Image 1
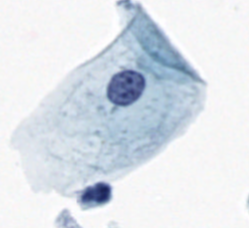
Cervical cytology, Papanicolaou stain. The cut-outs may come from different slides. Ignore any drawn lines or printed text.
{"finding": "intermediate squamous cell(s)", "category": "normal cellular component"}
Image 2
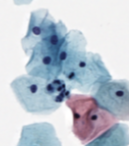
{"finding": "intermediate squamous cell(s)", "category": "normal cellular component"}
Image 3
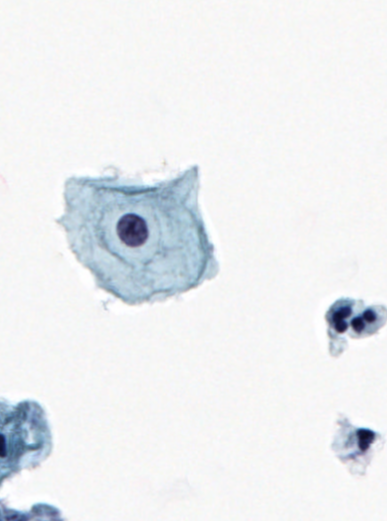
{"finding": "intermediate squamous cell(s)", "category": "normal cellular component"}
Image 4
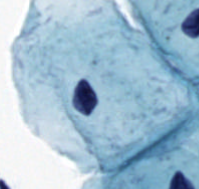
{"finding": "superficial squamous cell(s)", "category": "normal cellular component"}
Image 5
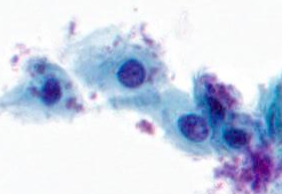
{"finding": "ASC-US", "category": "epithelial cell abnormality, squamous"}